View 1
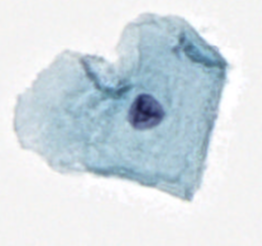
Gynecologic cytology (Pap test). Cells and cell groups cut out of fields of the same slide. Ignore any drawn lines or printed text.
{"finding": "intermediate squamous cell(s)", "category": "normal cellular component"}
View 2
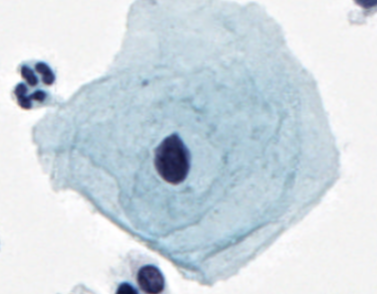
{"finding": "intermediate squamous cell(s)", "category": "normal cellular component"}
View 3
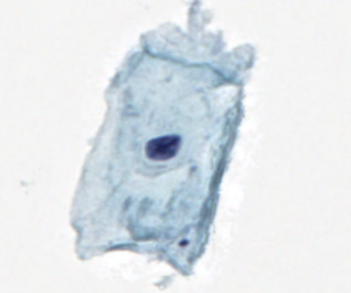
{"finding": "intermediate squamous cell(s)", "category": "normal cellular component"}
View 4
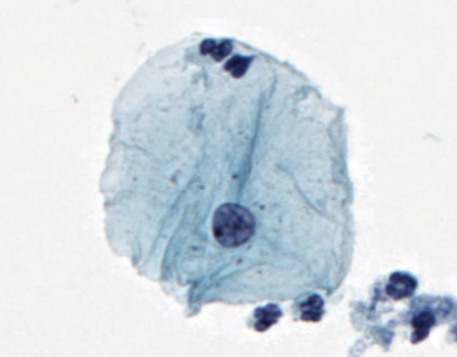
{"finding": "intermediate squamous cell(s)", "category": "normal cellular component"}
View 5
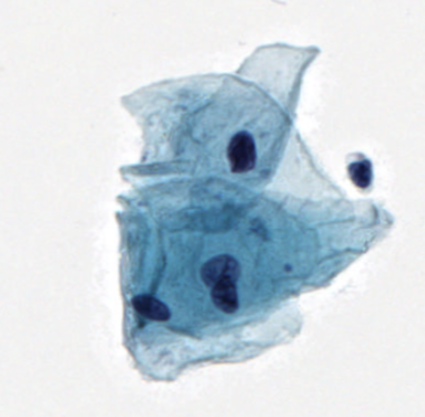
{"finding": "intermediate squamous cell(s)", "category": "normal cellular component"}
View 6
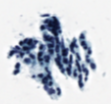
{"finding": "endocervical cell(s)", "category": "normal cellular component"}
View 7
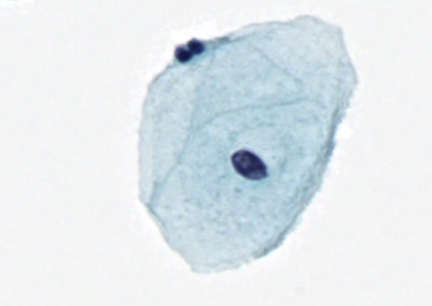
{"finding": "superficial squamous cell(s)", "category": "normal cellular component"}
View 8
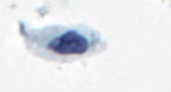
{"finding": "endocervical cell(s)", "category": "normal cellular component"}